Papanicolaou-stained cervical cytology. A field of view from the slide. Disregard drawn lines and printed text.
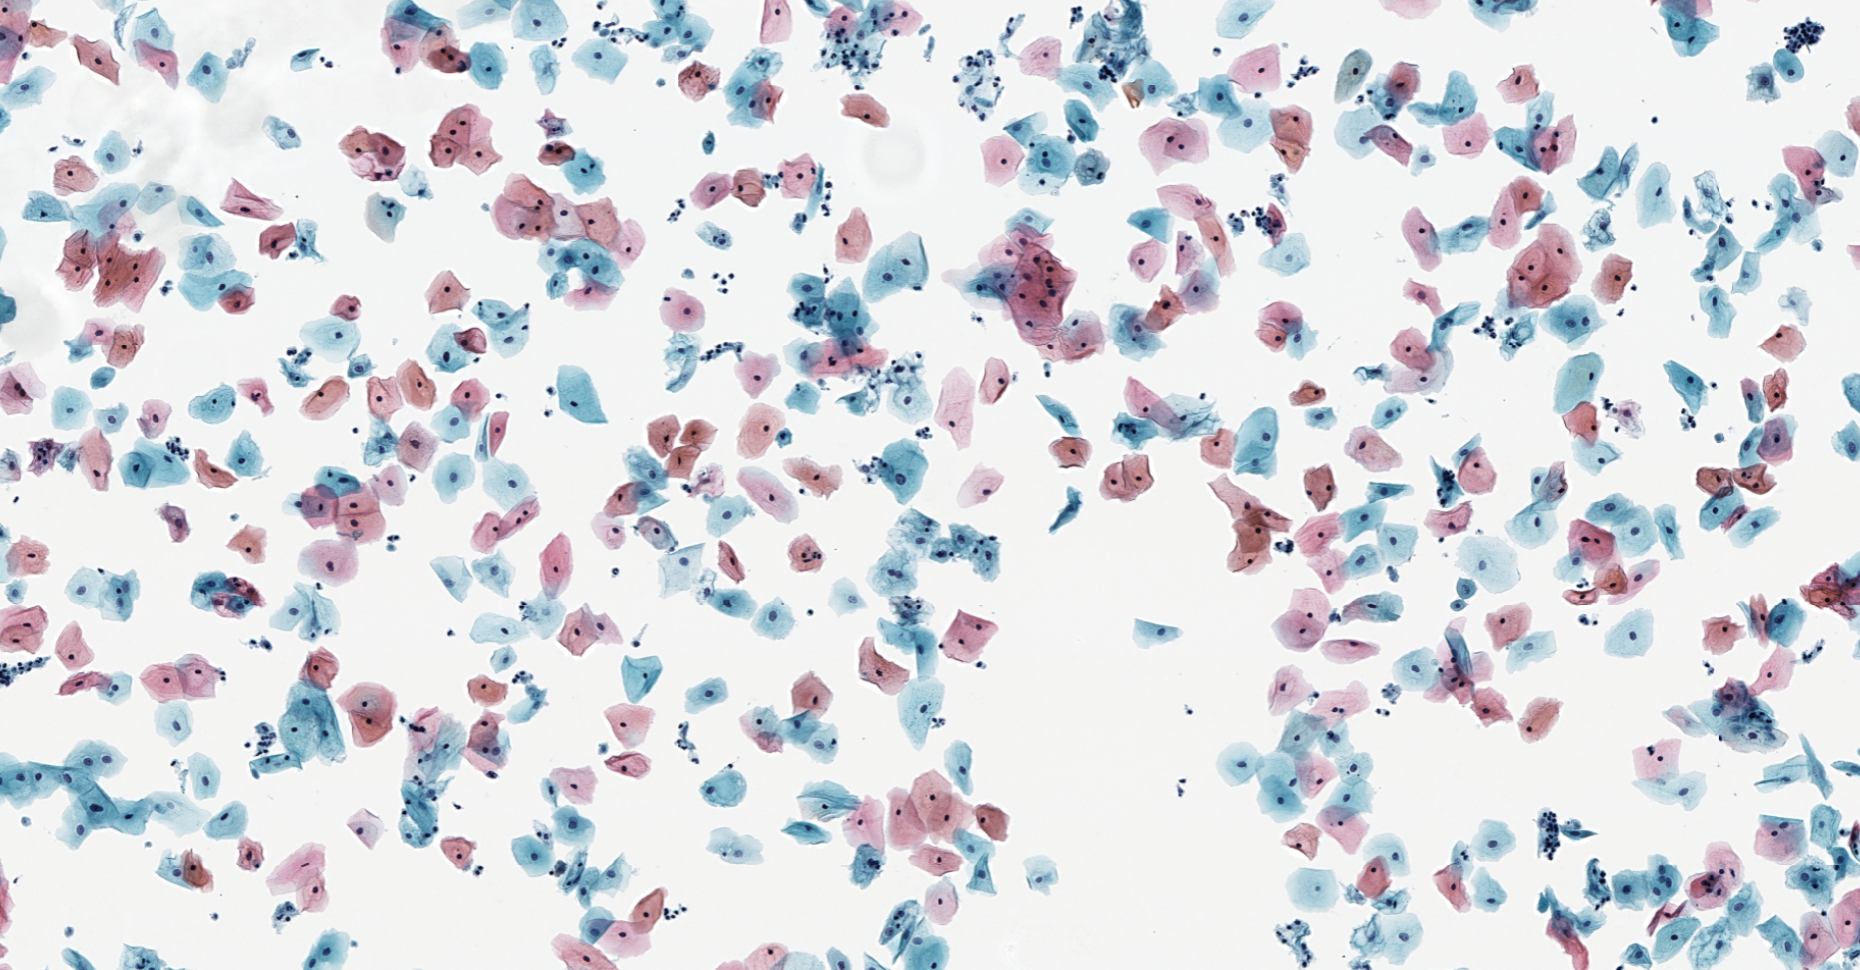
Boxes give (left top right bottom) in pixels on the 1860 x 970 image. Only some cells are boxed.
1. Intermediate squamous cell(s): (828 411 984 586)